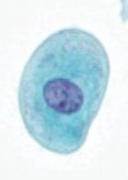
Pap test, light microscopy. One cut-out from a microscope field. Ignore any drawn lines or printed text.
Squamous metaplasia.